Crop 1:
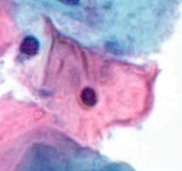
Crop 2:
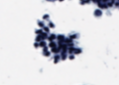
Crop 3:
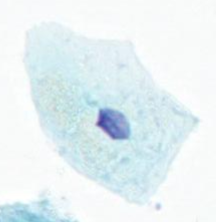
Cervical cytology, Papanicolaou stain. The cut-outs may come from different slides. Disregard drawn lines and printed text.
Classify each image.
Crop 1: superficial squamous cell(s)
Crop 2: endocervical glandular cell(s)
Crop 3: intermediate squamous cell(s)